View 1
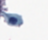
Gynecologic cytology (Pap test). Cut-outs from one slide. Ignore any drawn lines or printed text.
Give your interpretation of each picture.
Squamous metaplasia.
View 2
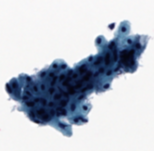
The finding here is squamous metaplasia.